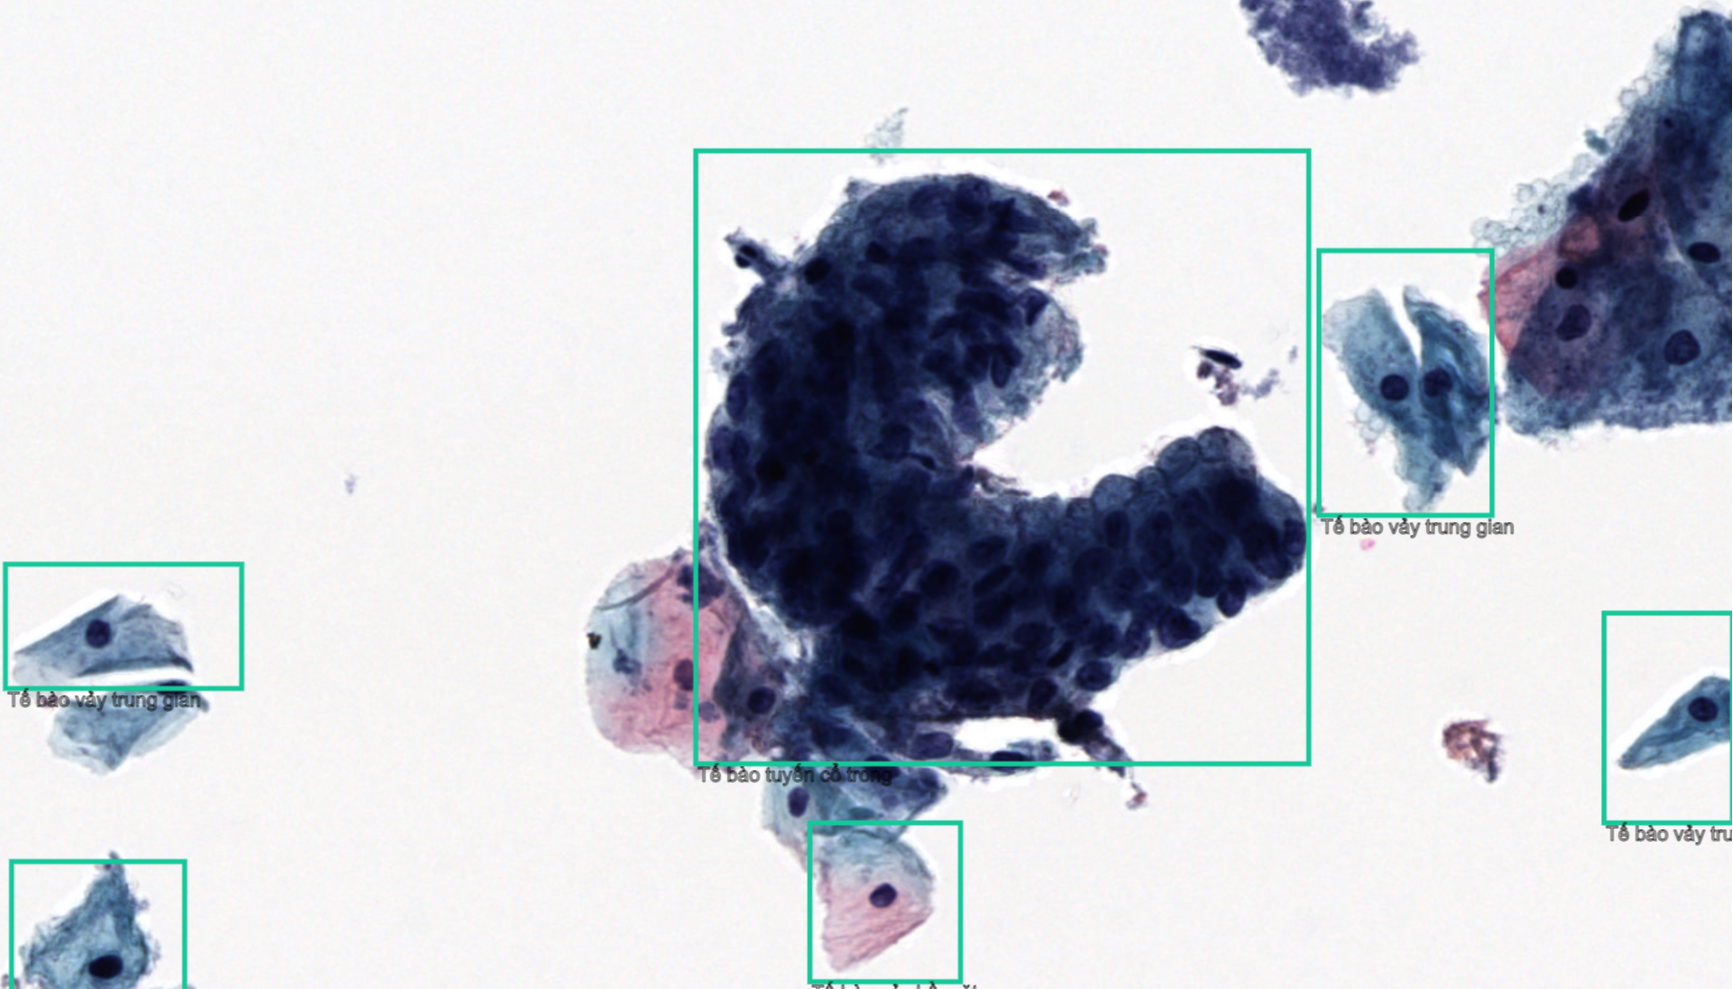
Pap test, light microscopy.
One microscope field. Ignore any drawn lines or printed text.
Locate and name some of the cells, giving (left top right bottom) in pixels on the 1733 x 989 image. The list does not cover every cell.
- (6 565 242 689): intermediate squamous cell(s)
- (12 862 185 989): intermediate squamous cell(s)
- (39 675 244 777): intermediate squamous cell(s)
- (562 524 735 777): superficial squamous cell(s)
- (601 540 766 781): superficial squamous cell(s)
- (682 105 1334 726): endocervical glandular cell(s)
- (804 819 959 986): superficial squamous cell(s)
- (1319 251 1493 516): atypical squamous cells of undetermined significance (ASC-US)
- (1605 614 1733 823): intermediate squamous cell(s)